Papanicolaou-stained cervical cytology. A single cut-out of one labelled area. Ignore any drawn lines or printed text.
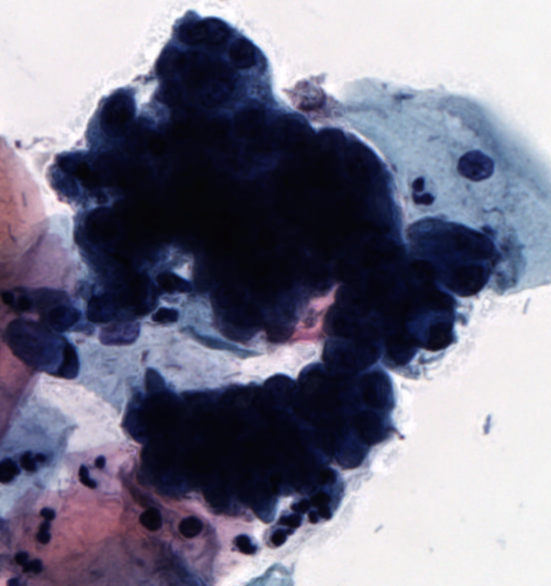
Finding: endometrial cells